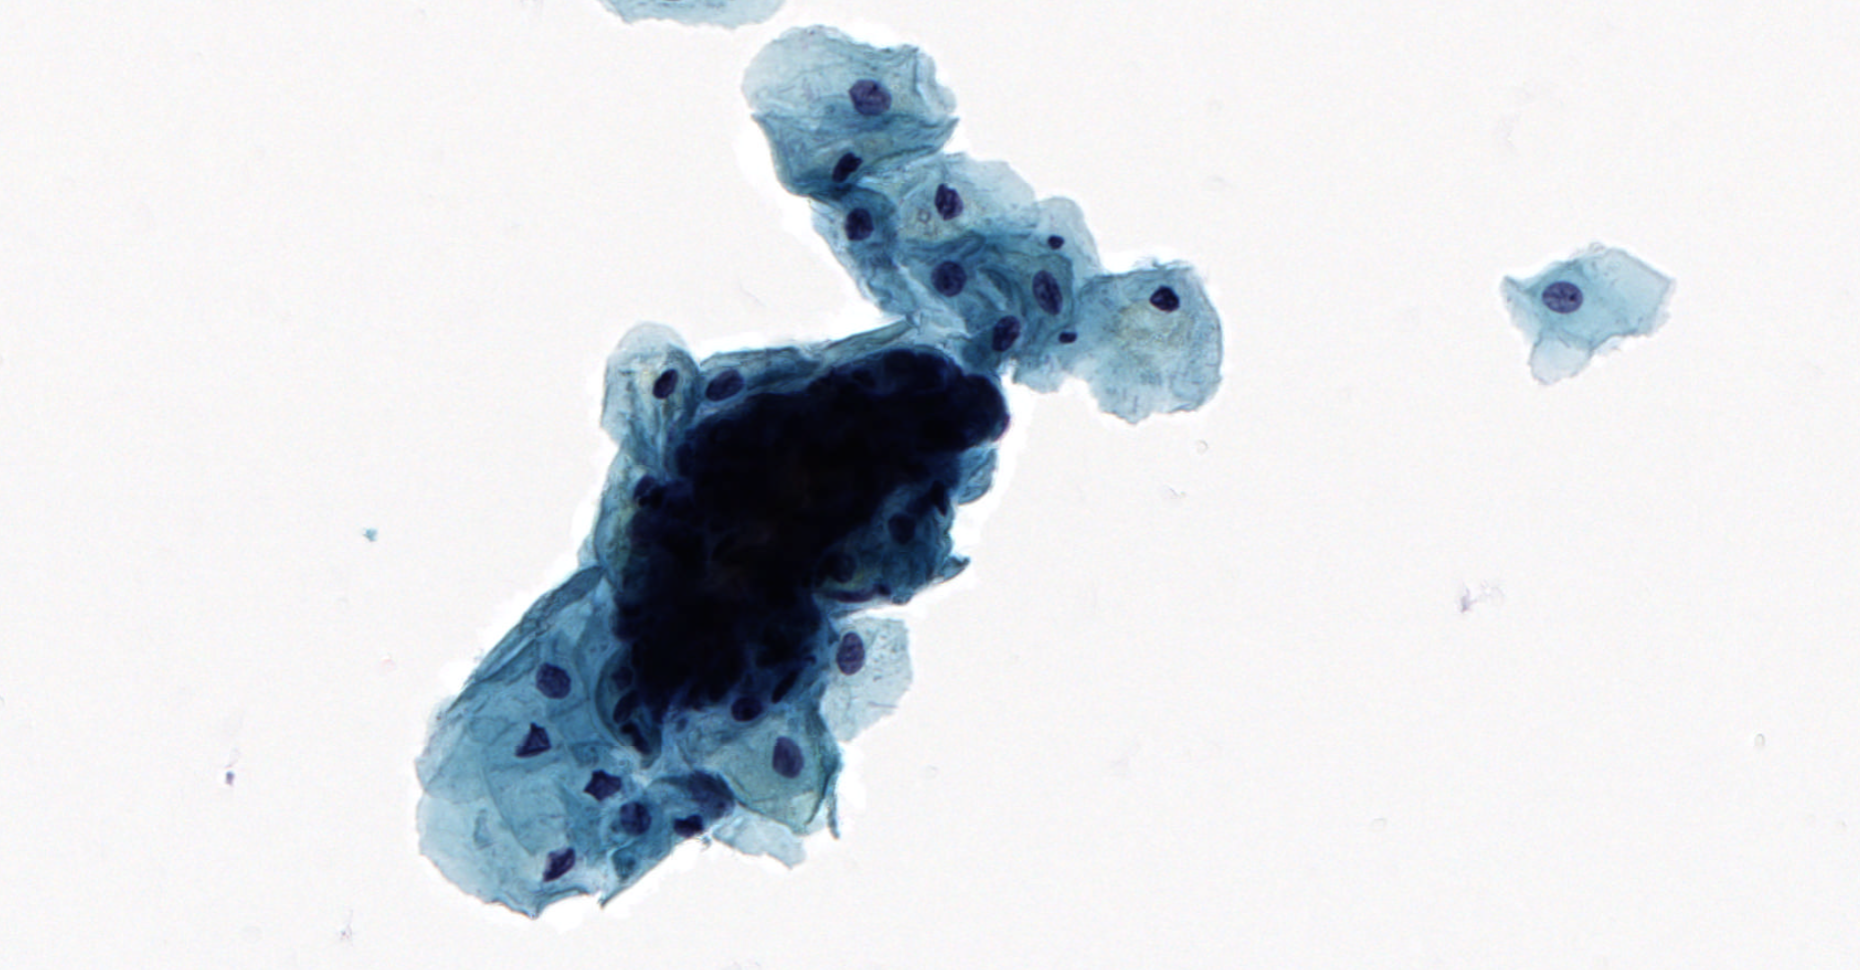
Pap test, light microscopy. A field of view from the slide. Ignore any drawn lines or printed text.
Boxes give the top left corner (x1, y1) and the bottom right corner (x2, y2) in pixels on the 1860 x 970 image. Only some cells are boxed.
- x1=544, y1=345, x2=1118, y2=725: ASC-H
- x1=736, y1=1, x2=979, y2=180: intermediate squamous cell(s)
- x1=1480, y1=209, x2=1713, y2=403: intermediate squamous cell(s)